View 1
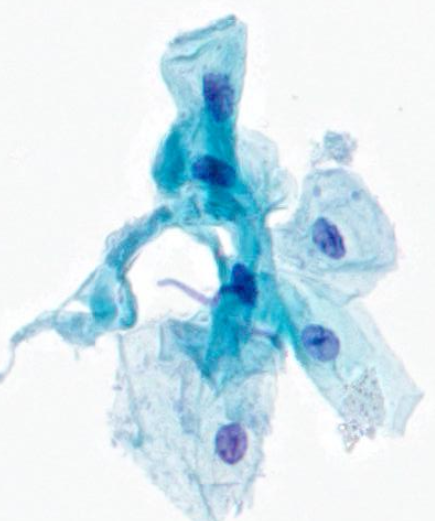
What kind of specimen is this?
Cervical Pap test under the microscope.
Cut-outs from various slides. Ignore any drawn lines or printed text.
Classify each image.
Intermediate squamous cell(s).
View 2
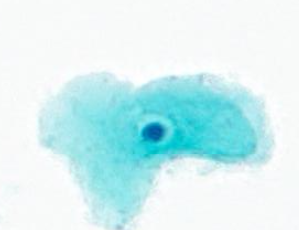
The finding here is superficial squamous cell(s).